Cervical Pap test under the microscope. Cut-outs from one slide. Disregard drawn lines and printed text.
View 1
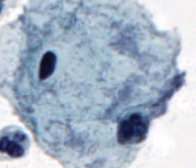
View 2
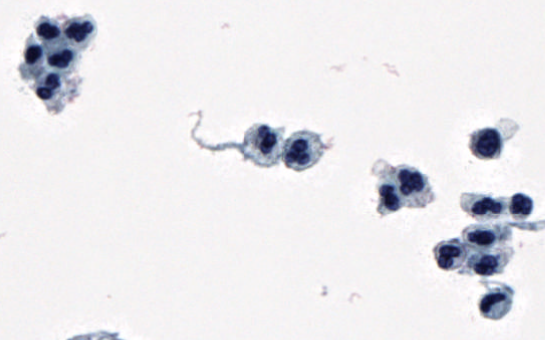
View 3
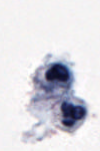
View 1: intermediate squamous cell(s)
View 2: neutrophil(s)
View 3: neutrophil(s)